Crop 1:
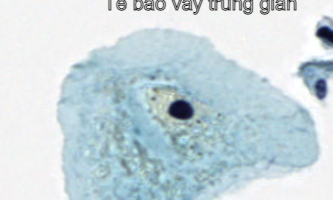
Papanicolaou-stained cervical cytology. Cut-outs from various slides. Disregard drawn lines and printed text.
Finding: intermediate squamous cell(s)
Category: normal cellular component
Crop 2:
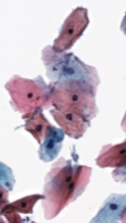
Finding: Candida spp.
Category: organism
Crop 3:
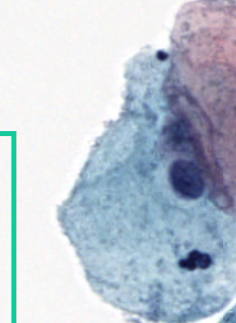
Finding: Gardnerella vaginalis (shift in flora suggestive of bacterial vaginosis)
Category: organism
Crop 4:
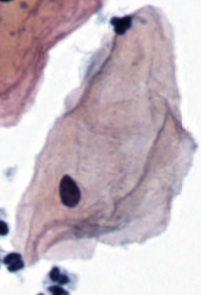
Finding: superficial squamous cell(s)
Category: normal cellular component
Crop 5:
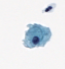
Finding: parabasal cell(s)
Category: normal cellular component
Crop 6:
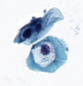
Finding: low-grade squamous intraepithelial lesion (LSIL)
Category: epithelial cell abnormality, squamous